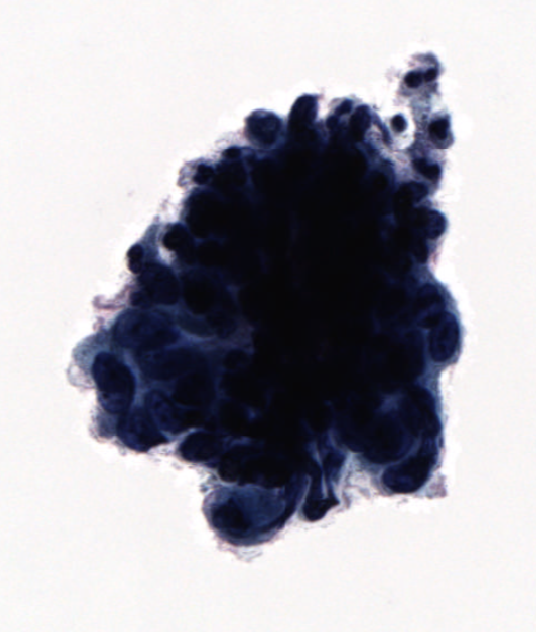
Cervical Pap test under the microscope.
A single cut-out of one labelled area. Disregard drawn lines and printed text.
Read as high-grade squamous intraepithelial lesion (HSIL).